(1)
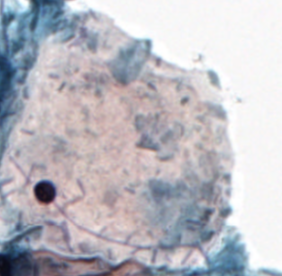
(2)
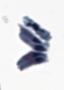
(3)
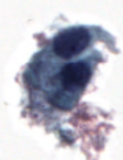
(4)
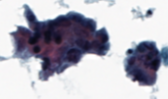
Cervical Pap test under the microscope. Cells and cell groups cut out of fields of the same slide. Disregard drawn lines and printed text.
Image 1: superficial squamous cell(s)
Image 2: endocervical glandular cell(s)
Image 3: endocervical glandular cell(s)
Image 4: endocervical glandular cell(s)